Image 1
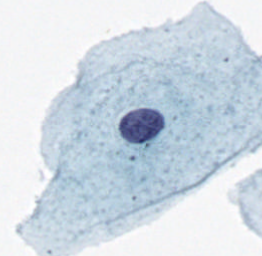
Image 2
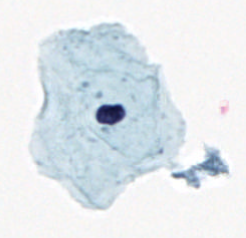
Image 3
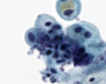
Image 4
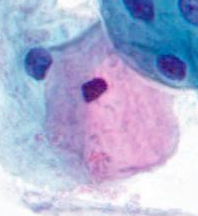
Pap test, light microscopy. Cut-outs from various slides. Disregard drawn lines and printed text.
{"image_1": "intermediate squamous cell(s)", "image_2": "intermediate squamous cell(s)", "image_3": "ASC-H", "image_4": "LSIL"}